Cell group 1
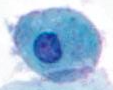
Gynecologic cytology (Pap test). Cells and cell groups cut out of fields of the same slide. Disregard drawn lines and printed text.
Squamous metaplasia.
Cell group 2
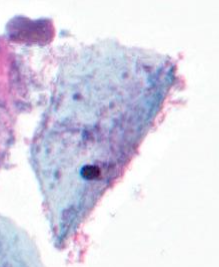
Gardnerella vaginalis.
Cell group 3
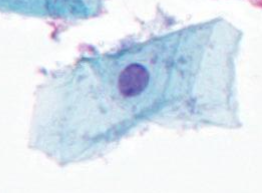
Interpretation: intermediate squamous cell(s).